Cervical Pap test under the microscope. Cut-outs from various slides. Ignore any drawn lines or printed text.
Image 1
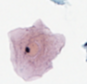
{"finding": "superficial squamous cell(s)", "category": "normal cellular component"}
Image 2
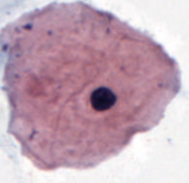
{"finding": "superficial squamous cell(s)", "category": "normal cellular component"}